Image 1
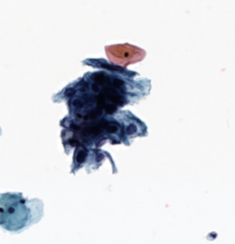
Gynecologic cytology (Pap test).
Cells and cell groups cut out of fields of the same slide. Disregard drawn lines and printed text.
The finding here is LSIL.
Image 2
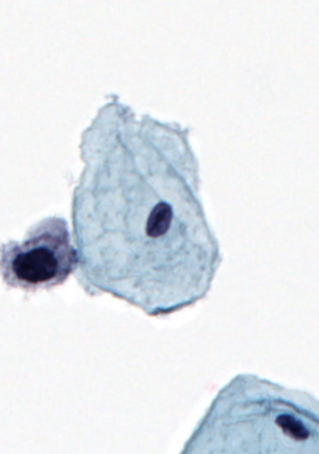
Seen here: intermediate squamous cell(s) (category: normal cellular component).
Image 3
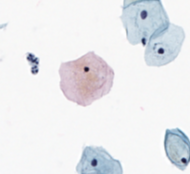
Superficial squamous cell(s). Category: normal cellular component.
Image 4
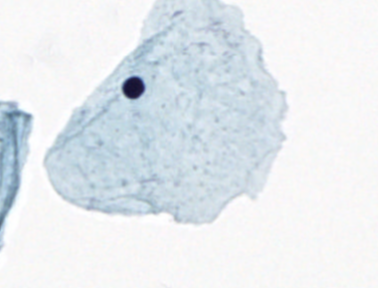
Interpretation: superficial squamous cell(s).
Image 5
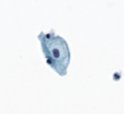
Intermediate squamous cell(s).